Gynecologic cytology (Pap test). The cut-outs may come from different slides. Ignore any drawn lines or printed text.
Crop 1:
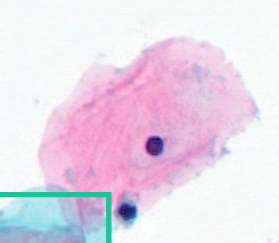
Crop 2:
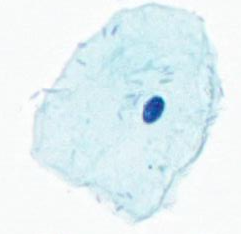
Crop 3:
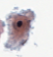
Crop 1: superficial squamous cell(s)
Crop 2: superficial squamous cell(s)
Crop 3: Gardnerella vaginalis (shift in flora suggestive of bacterial vaginosis)